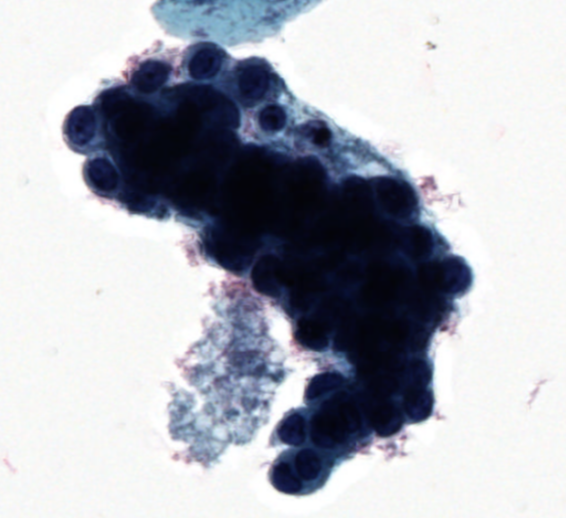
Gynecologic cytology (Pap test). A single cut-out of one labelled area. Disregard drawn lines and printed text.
Endometrial cells.